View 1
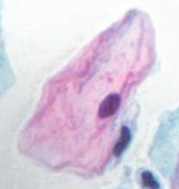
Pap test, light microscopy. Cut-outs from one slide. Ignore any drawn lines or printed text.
Superficial squamous cell(s). Category: normal cellular component.
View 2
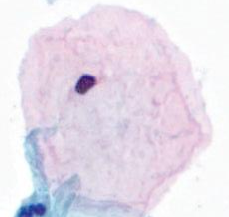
Seen here: superficial squamous cell(s) (category: normal cellular component).
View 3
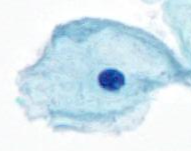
Intermediate squamous cell(s).
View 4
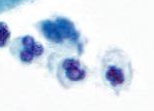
Read as neutrophil(s).
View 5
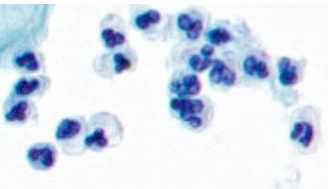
The finding here is neutrophil(s).
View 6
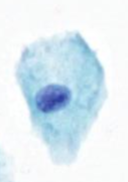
Intermediate squamous cell(s). Category: normal cellular component.